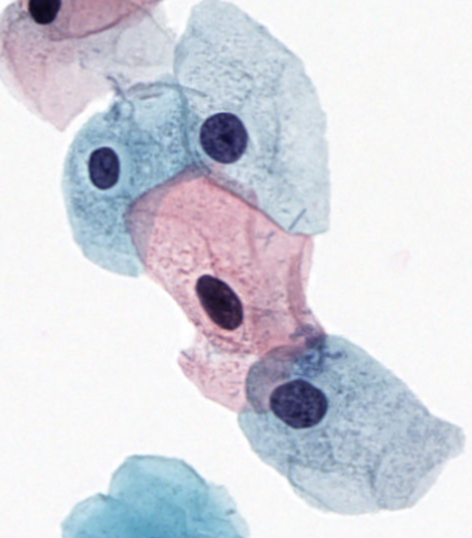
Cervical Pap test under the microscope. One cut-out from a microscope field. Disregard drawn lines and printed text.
Finding: atypical squamous cells of undetermined significance (ASC-US)
Category: epithelial cell abnormality, squamous